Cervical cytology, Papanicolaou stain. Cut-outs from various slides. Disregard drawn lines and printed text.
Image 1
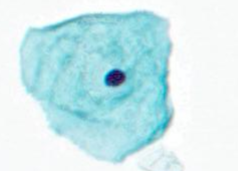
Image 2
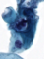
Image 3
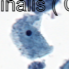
Image 1: superficial squamous cell(s)
Image 2: low-grade squamous intraepithelial lesion (LSIL)
Image 3: Gardnerella vaginalis (shift in flora suggestive of bacterial vaginosis)